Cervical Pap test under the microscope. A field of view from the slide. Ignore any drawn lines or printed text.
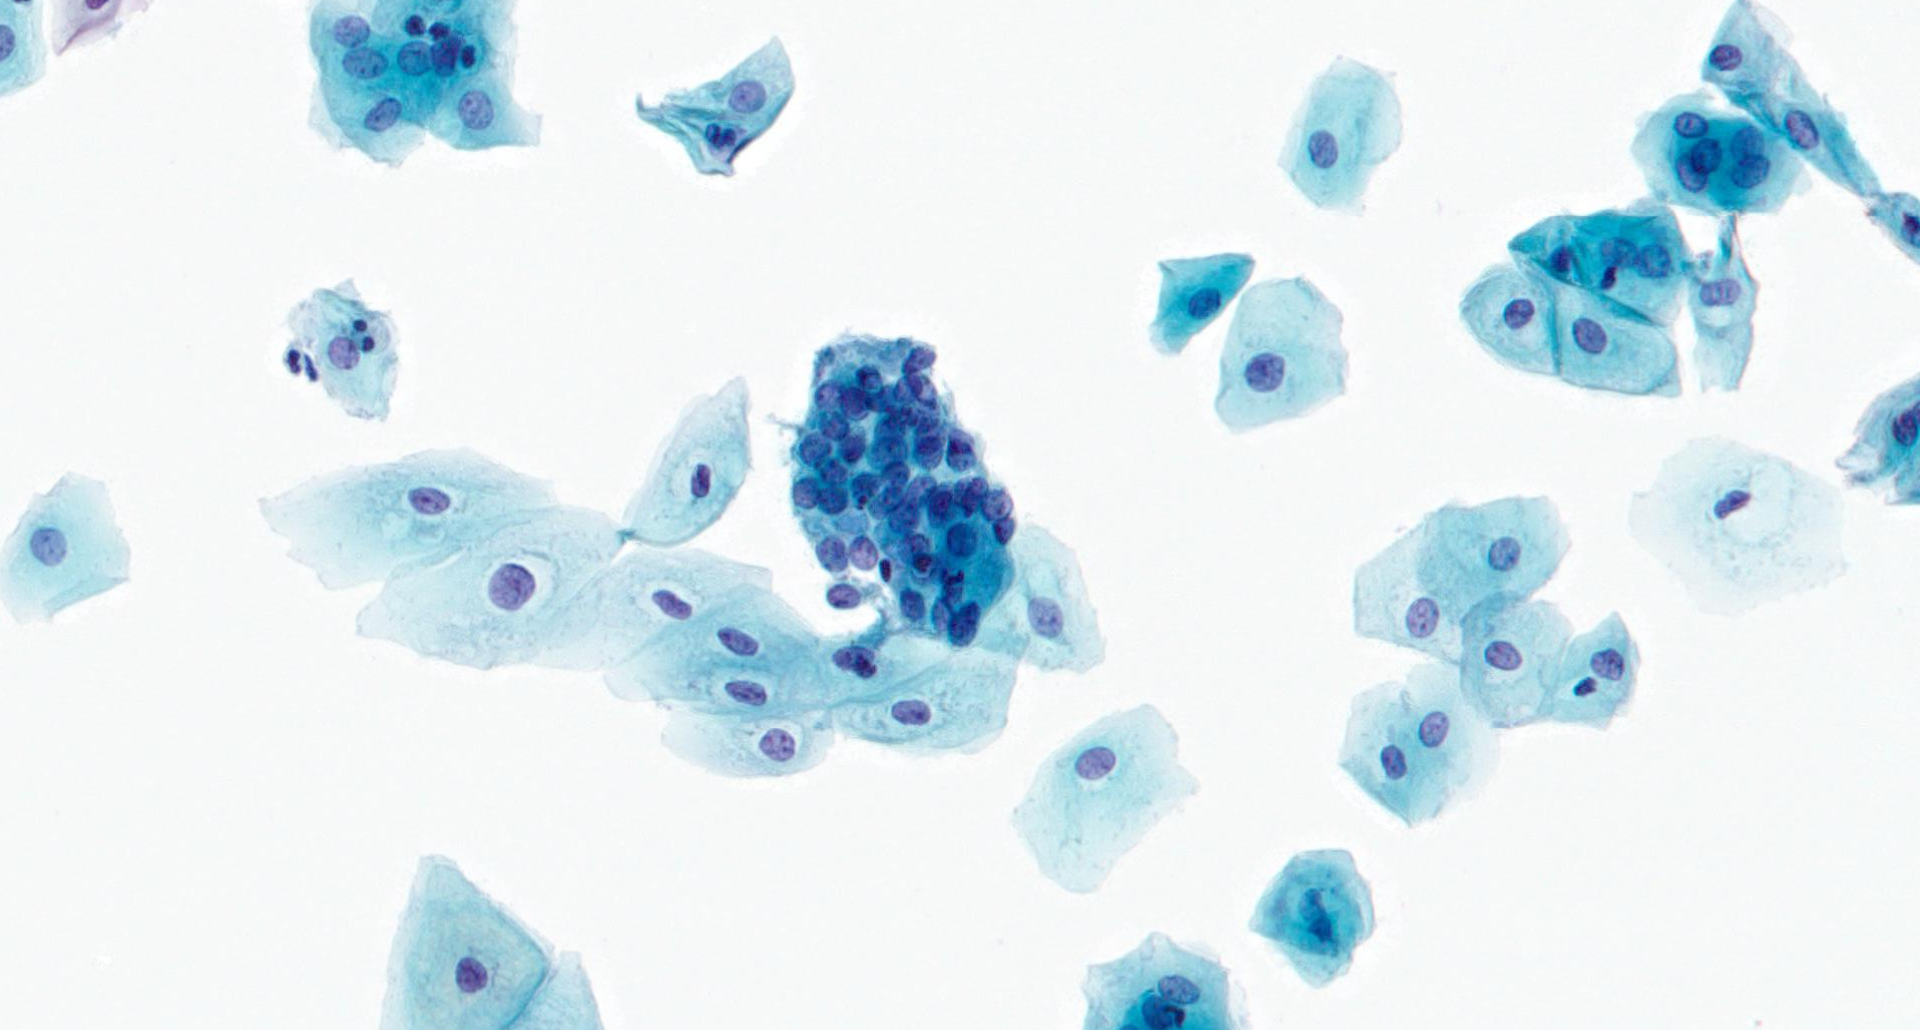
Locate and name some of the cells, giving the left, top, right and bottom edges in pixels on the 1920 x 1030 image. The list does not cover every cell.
Intermediate squamous cell(s) at left=386, top=514, right=626, bottom=686
Endocervical glandular cell(s) at left=782, top=330, right=1045, bottom=645
Intermediate squamous cell(s) at left=974, top=713, right=1248, bottom=887
Intermediate squamous cell(s) at left=1193, top=266, right=1376, bottom=460
Intermediate squamous cell(s) at left=1423, top=584, right=1603, bottom=752